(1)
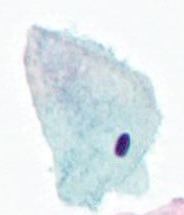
Gynecologic cytology (Pap test).
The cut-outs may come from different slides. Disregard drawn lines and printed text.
Superficial squamous cell(s).
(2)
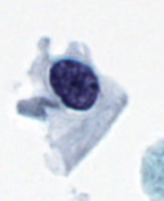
Interpretation: atypical squamous cells, cannot exclude HSIL (ASC-H).
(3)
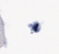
The finding here is polymorphonuclear neutrophil(s).
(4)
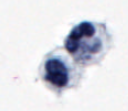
Read as polymorphonuclear neutrophil(s).
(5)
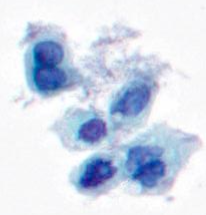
Interpretation: HSIL.
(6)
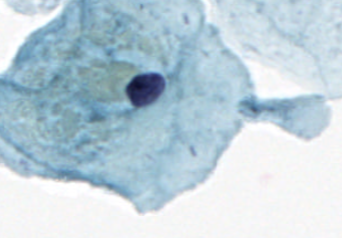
Intermediate squamous cell(s).
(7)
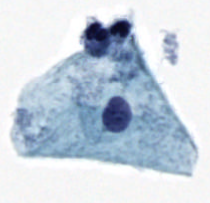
Interpretation: intermediate squamous cell(s).
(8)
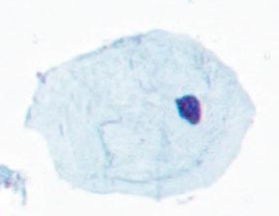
This shows intermediate squamous cell(s).